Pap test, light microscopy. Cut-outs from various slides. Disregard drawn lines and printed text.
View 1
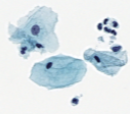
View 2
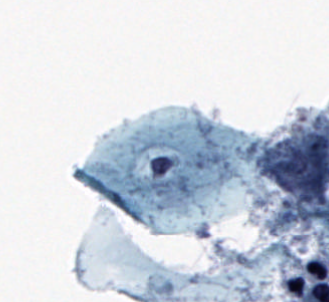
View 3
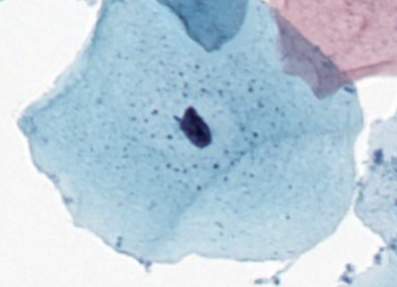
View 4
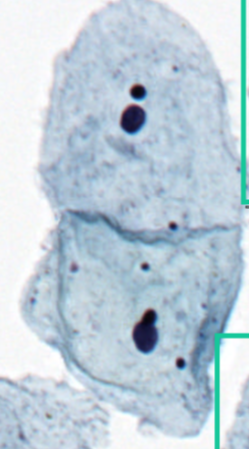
View 1: intermediate squamous cell(s)
View 2: squamous cell(s) with a perinuclear halo
View 3: superficial squamous cell(s)
View 4: superficial squamous cell(s)